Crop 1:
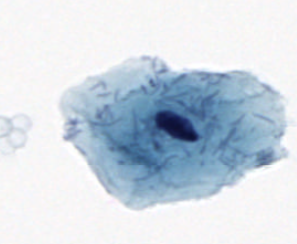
Cervical Pap test under the microscope.
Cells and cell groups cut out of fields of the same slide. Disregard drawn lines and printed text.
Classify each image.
Intermediate squamous cell(s).
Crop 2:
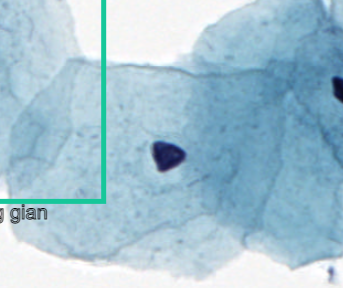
The finding here is intermediate squamous cell(s).
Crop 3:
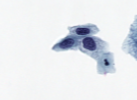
ASC-H.
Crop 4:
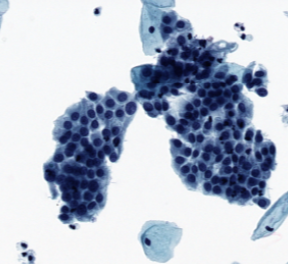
Endocervical glandular cell(s). Category: normal cellular component.
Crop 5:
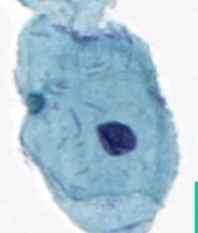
Read as intermediate squamous cell(s).